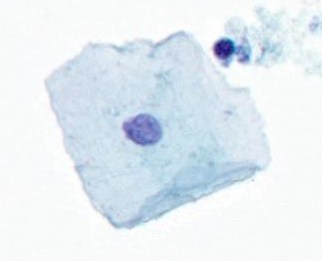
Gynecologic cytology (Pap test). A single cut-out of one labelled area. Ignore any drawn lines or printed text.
Intermediate squamous cell(s).